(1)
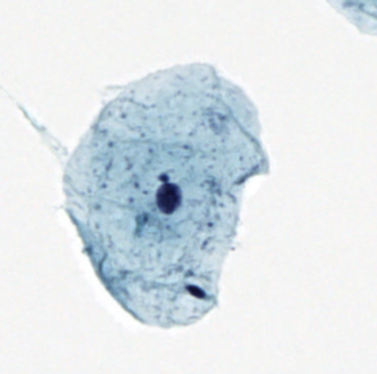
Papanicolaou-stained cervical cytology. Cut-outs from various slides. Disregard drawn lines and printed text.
Intermediate squamous cell(s). Category: normal cellular component.
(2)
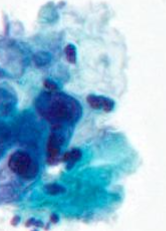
The finding here is LSIL.
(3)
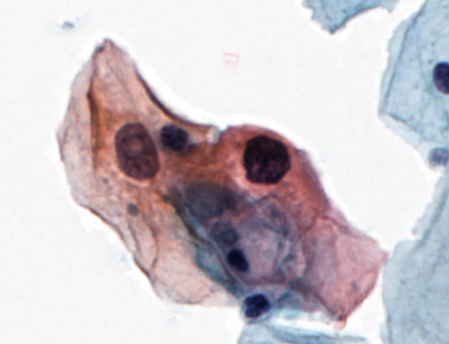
Interpretation: LSIL.
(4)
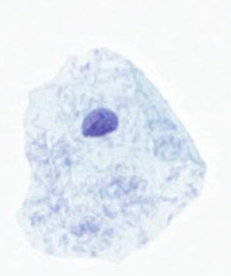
Interpretation: LSIL.
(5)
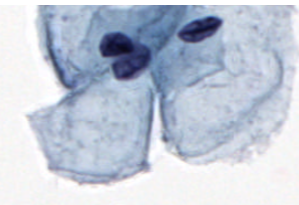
The finding here is intermediate squamous cell(s).